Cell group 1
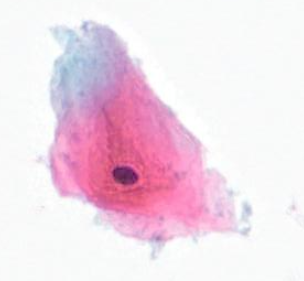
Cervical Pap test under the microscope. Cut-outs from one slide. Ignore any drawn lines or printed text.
Seen here: superficial squamous cell(s) (category: normal cellular component).
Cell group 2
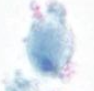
Trichomonas vaginalis. Category: organism.
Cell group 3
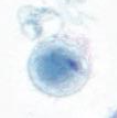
Read as Trichomonas vaginalis.
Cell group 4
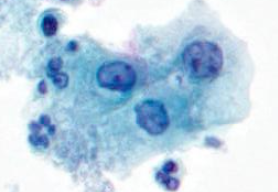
Squamous metaplasia.
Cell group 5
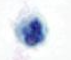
The finding here is neutrophil(s).
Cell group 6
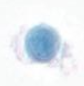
Trichomonas vaginalis. Category: organism.